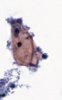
Gynecologic cytology (Pap test).
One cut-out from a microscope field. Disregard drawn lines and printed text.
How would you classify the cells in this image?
Superficial squamous cell(s). Category: normal cellular component.